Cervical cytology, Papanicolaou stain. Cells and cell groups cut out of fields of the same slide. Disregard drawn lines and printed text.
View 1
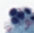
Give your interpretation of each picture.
The finding here is histiocyte(s).
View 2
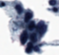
Endometrial cells with repair.
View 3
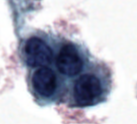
The finding here is endocervical cells with repair.
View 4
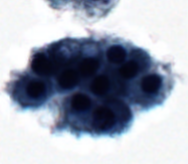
Histiocyte(s).
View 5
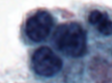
This shows histiocyte(s).